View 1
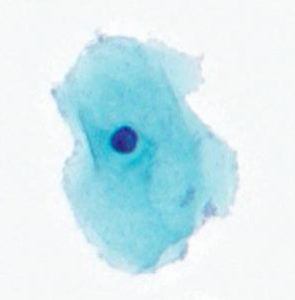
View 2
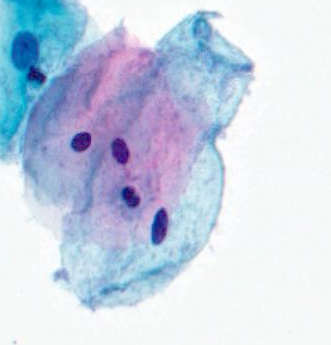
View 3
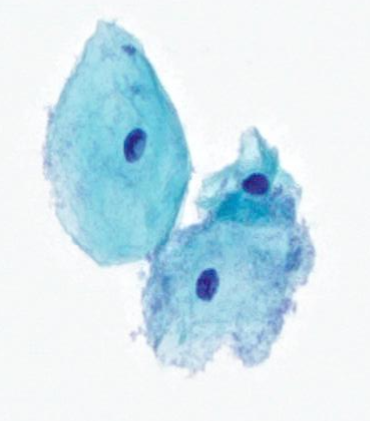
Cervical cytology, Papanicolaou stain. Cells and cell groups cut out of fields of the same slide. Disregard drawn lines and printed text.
View 1: superficial squamous cell(s)
View 2: superficial squamous cell(s)
View 3: intermediate squamous cell(s)